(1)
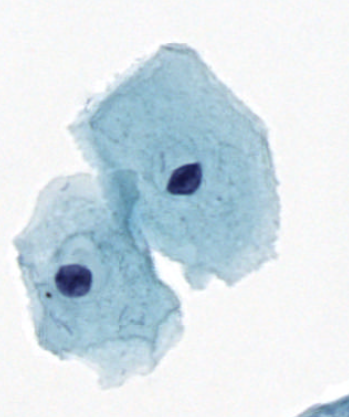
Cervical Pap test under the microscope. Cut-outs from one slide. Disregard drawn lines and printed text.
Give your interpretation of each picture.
The finding here is intermediate squamous cell(s).
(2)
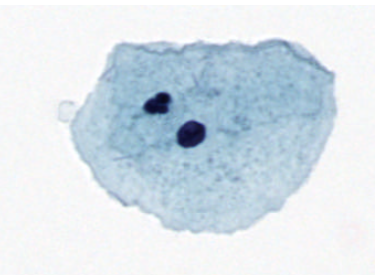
Seen here: intermediate squamous cell(s) (category: normal cellular component).
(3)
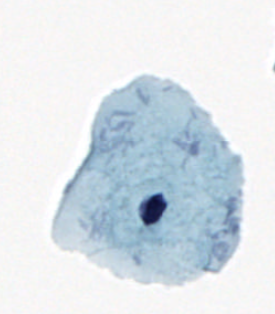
Seen here: intermediate squamous cell(s) (category: normal cellular component).
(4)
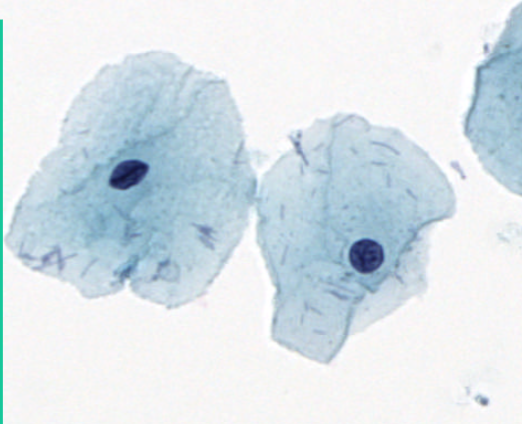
Interpretation: intermediate squamous cell(s).
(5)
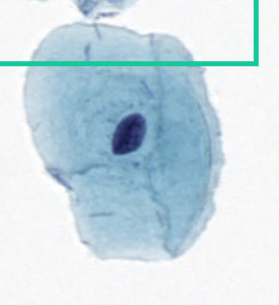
This shows intermediate squamous cell(s).